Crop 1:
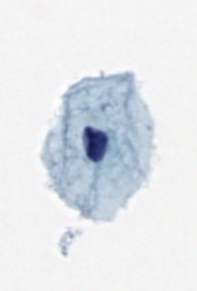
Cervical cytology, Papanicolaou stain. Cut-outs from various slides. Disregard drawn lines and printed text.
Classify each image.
Seen here: superficial squamous cell(s) (category: normal cellular component).
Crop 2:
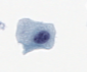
The finding here is intermediate squamous cell(s).
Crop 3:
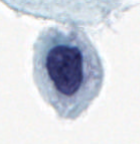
The finding here is high-grade squamous intraepithelial lesion (HSIL).
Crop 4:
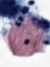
Superficial squamous cell(s).
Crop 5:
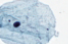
Superficial squamous cell(s).
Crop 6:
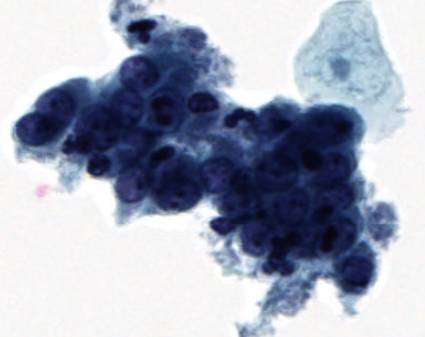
Seen here: ASC-H (category: epithelial cell abnormality, squamous).